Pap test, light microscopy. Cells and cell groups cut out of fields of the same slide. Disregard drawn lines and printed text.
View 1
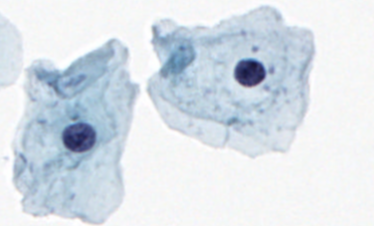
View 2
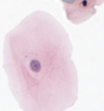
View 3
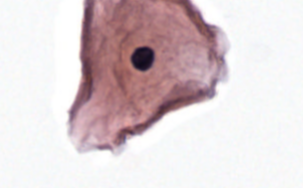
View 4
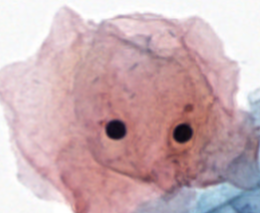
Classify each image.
View 1: intermediate squamous cell(s)
View 2: superficial squamous cell(s)
View 3: superficial squamous cell(s)
View 4: superficial squamous cell(s)